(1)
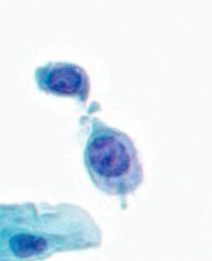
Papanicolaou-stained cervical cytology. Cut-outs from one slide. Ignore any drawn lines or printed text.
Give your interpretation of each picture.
The finding here is HSIL.
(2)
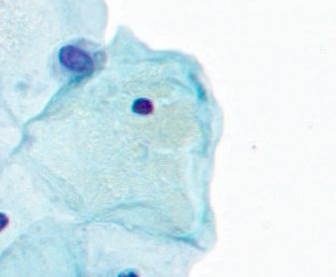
This shows superficial squamous cell(s).
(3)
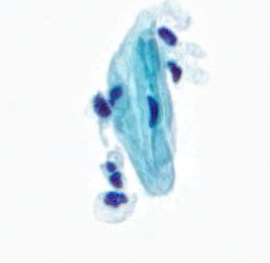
This shows superficial squamous cell(s).
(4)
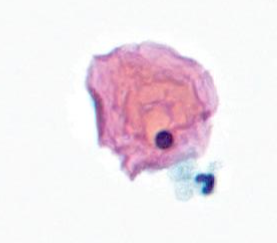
Superficial squamous cell(s).
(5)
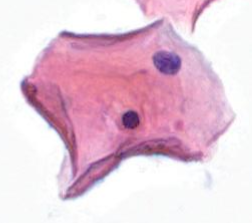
Seen here: superficial squamous cell(s) (category: normal cellular component).